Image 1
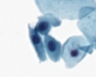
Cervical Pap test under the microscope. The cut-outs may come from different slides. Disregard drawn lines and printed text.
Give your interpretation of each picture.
Squamous metaplasia. Category: non-neoplastic finding.
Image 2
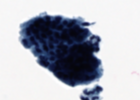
Seen here: endocervical cell(s) (category: normal cellular component).